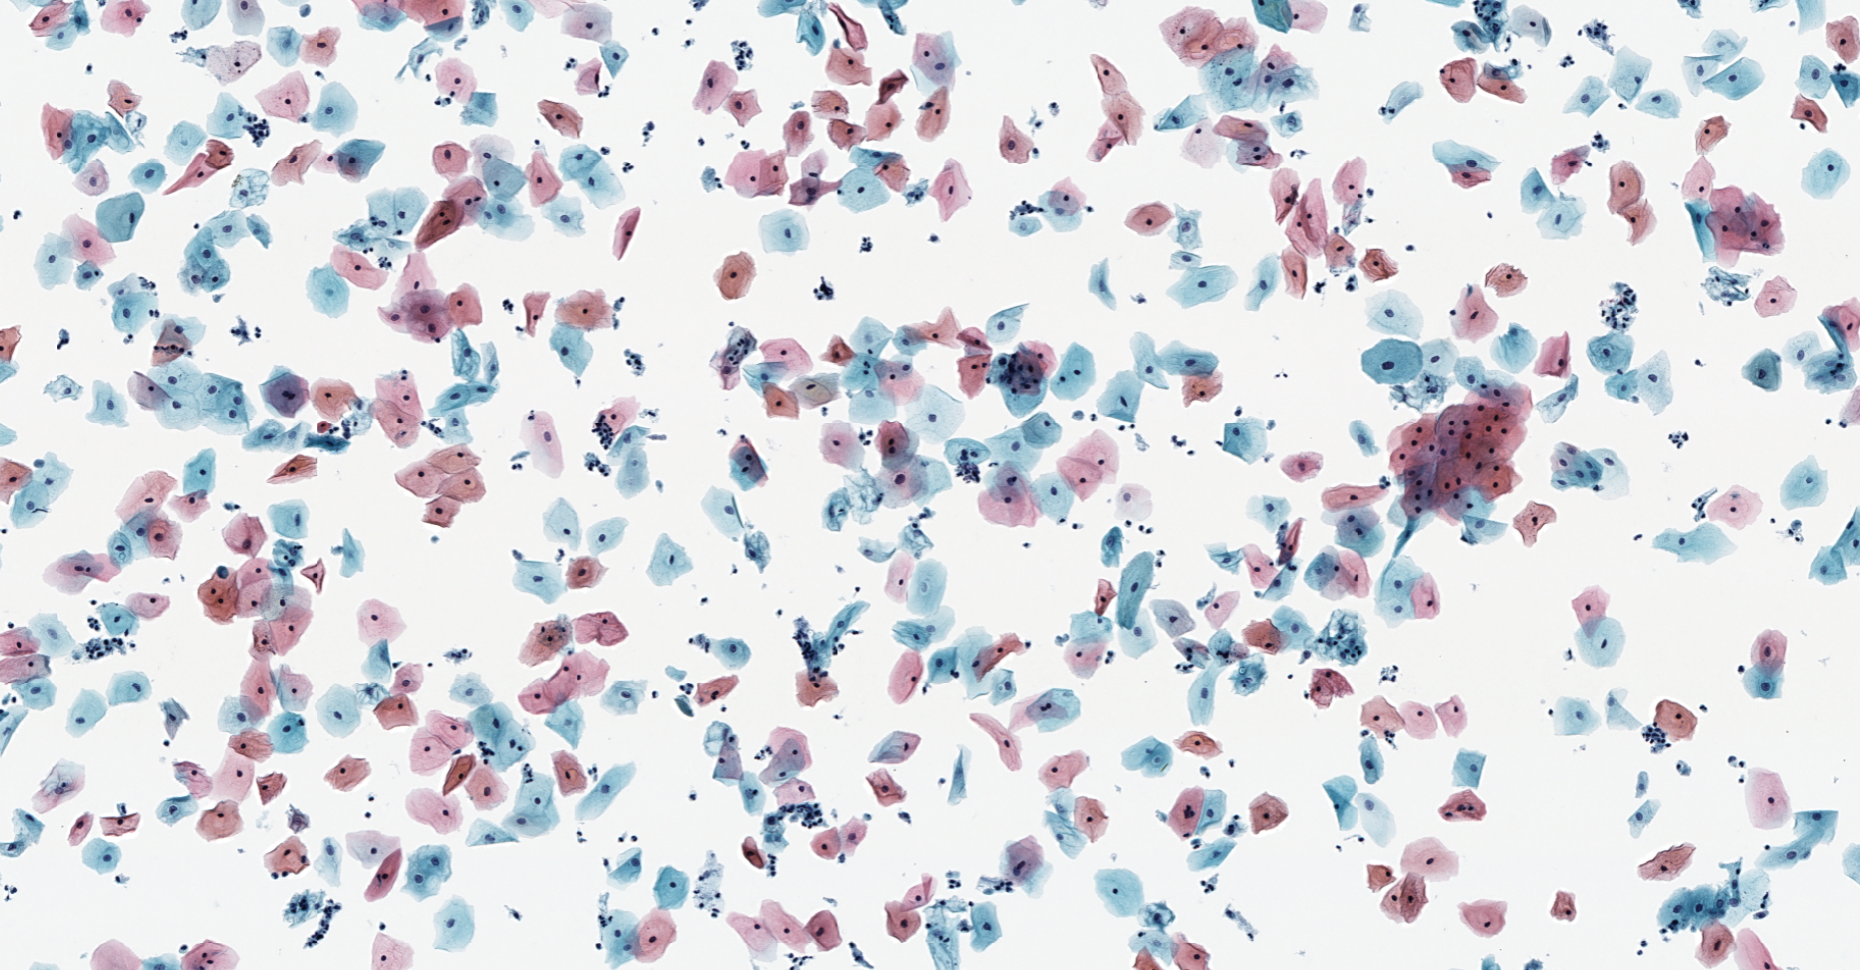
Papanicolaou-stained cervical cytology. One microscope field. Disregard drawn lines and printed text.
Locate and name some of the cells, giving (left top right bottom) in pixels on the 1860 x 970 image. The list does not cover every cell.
Squamous cell(s) with repair at (835 421 980 552)